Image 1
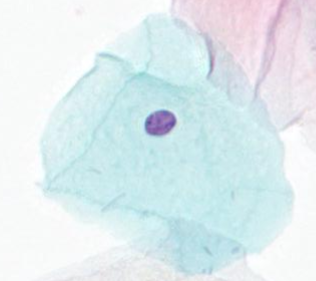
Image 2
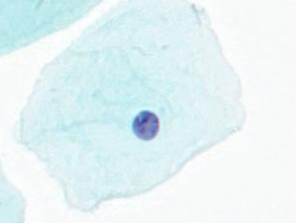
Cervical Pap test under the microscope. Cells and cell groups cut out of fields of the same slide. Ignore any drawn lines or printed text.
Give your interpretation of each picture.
Image 1: superficial squamous cell(s)
Image 2: intermediate squamous cell(s)